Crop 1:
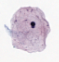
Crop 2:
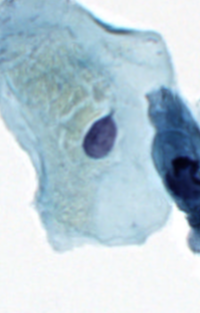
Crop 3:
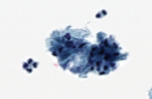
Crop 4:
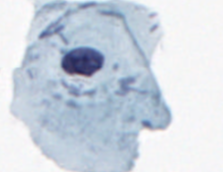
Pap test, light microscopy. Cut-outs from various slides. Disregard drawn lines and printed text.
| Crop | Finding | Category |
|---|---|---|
| 1 | superficial squamous cell(s) | normal cellular component |
| 2 | intermediate squamous cell(s) | normal cellular component |
| 3 | neutrophil(s) | - |
| 4 | intermediate squamous cell(s) | normal cellular component |